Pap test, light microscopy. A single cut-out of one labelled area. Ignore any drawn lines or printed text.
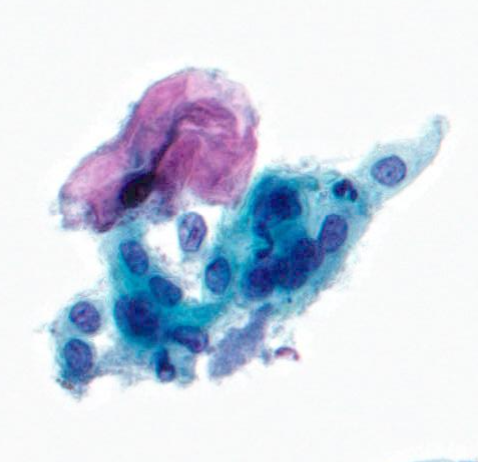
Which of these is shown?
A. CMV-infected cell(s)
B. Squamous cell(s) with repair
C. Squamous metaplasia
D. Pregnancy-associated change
C. Squamous metaplasia